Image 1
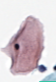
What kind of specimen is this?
Cervical cytology, Papanicolaou stain.
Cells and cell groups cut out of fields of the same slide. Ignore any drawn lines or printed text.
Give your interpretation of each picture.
Read as superficial squamous cell(s).
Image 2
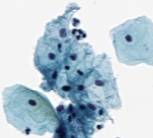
This shows intermediate squamous cell(s).
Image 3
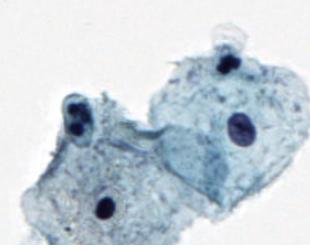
Intermediate squamous cell(s).